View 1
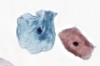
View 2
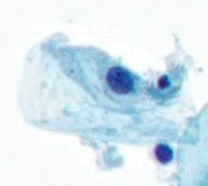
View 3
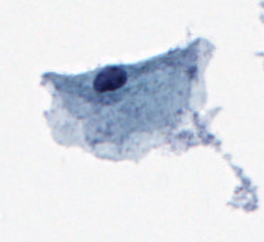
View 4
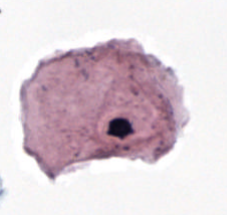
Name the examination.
Papanicolaou-stained cervical cytology.
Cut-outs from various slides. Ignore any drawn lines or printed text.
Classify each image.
View 1: superficial squamous cell(s)
View 2: intermediate squamous cell(s)
View 3: intermediate squamous cell(s)
View 4: superficial squamous cell(s)